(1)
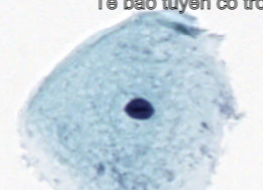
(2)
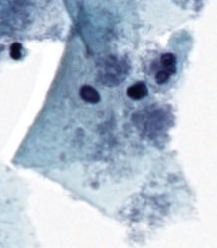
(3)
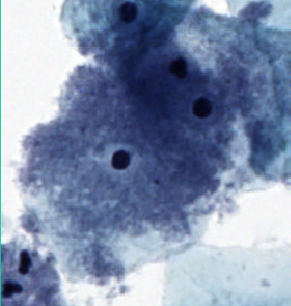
Cervical Pap test under the microscope.
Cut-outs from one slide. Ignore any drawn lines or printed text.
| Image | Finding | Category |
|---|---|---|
| 1 | intermediate squamous cell(s) | normal cellular component |
| 2 | intermediate squamous cell(s) | normal cellular component |
| 3 | shift in flora suggestive of bacterial vaginosis | organism |